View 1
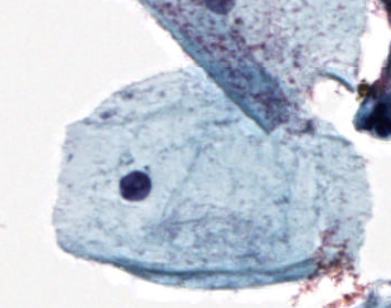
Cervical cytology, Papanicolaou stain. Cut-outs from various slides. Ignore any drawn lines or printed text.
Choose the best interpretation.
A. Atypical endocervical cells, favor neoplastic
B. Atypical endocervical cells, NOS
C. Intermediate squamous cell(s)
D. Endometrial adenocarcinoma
C. Intermediate squamous cell(s)
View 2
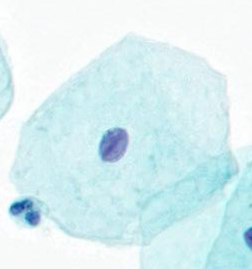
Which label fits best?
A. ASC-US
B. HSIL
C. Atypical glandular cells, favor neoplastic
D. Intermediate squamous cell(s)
D. Intermediate squamous cell(s)